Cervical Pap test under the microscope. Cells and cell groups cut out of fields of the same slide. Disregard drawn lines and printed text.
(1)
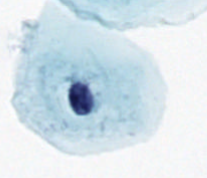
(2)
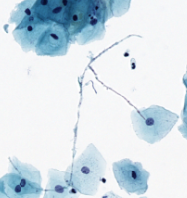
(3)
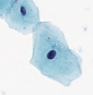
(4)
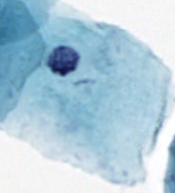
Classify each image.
Image 1: intermediate squamous cell(s)
Image 2: fungal organisms morphologically consistent with Candida spp.
Image 3: intermediate squamous cell(s)
Image 4: intermediate squamous cell(s)